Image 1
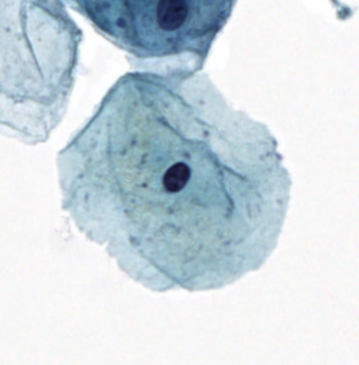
Gynecologic cytology (Pap test).
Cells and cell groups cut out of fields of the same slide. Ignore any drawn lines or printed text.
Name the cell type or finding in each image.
The finding here is superficial squamous cell(s).
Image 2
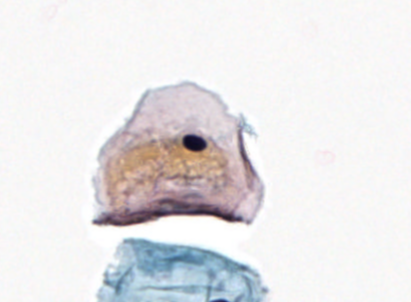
The finding here is superficial squamous cell(s).
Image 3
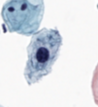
LSIL. Category: epithelial cell abnormality, squamous.